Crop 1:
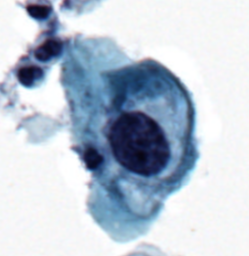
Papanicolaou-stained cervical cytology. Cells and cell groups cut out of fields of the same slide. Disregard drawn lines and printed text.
Low-grade squamous intraepithelial lesion (LSIL).
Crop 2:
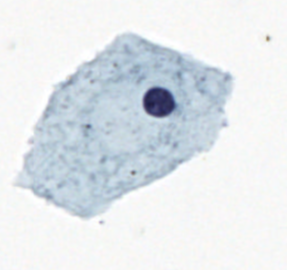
This shows intermediate squamous cell(s).
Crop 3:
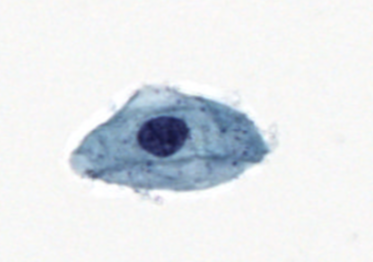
The finding here is squamous metaplasia.